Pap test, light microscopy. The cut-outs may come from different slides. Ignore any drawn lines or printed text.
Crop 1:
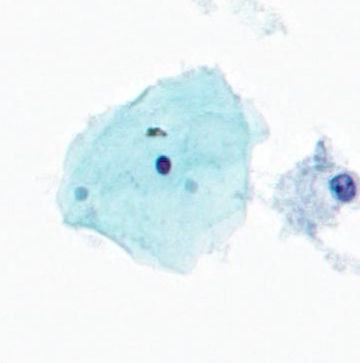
This shows superficial squamous cell(s).
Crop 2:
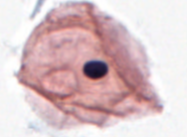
Superficial squamous cell(s). Category: normal cellular component.
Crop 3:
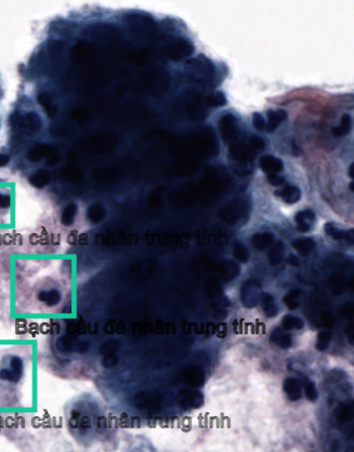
Endocervical cell(s). Category: normal cellular component.
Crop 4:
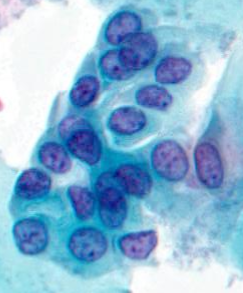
Interpretation: squamous metaplasia.
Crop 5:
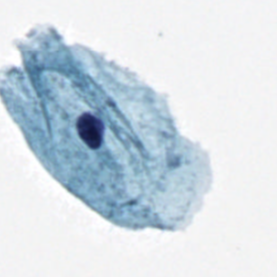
Read as intermediate squamous cell(s).
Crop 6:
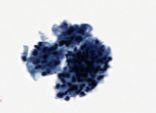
Interpretation: polymorphonuclear neutrophil(s).